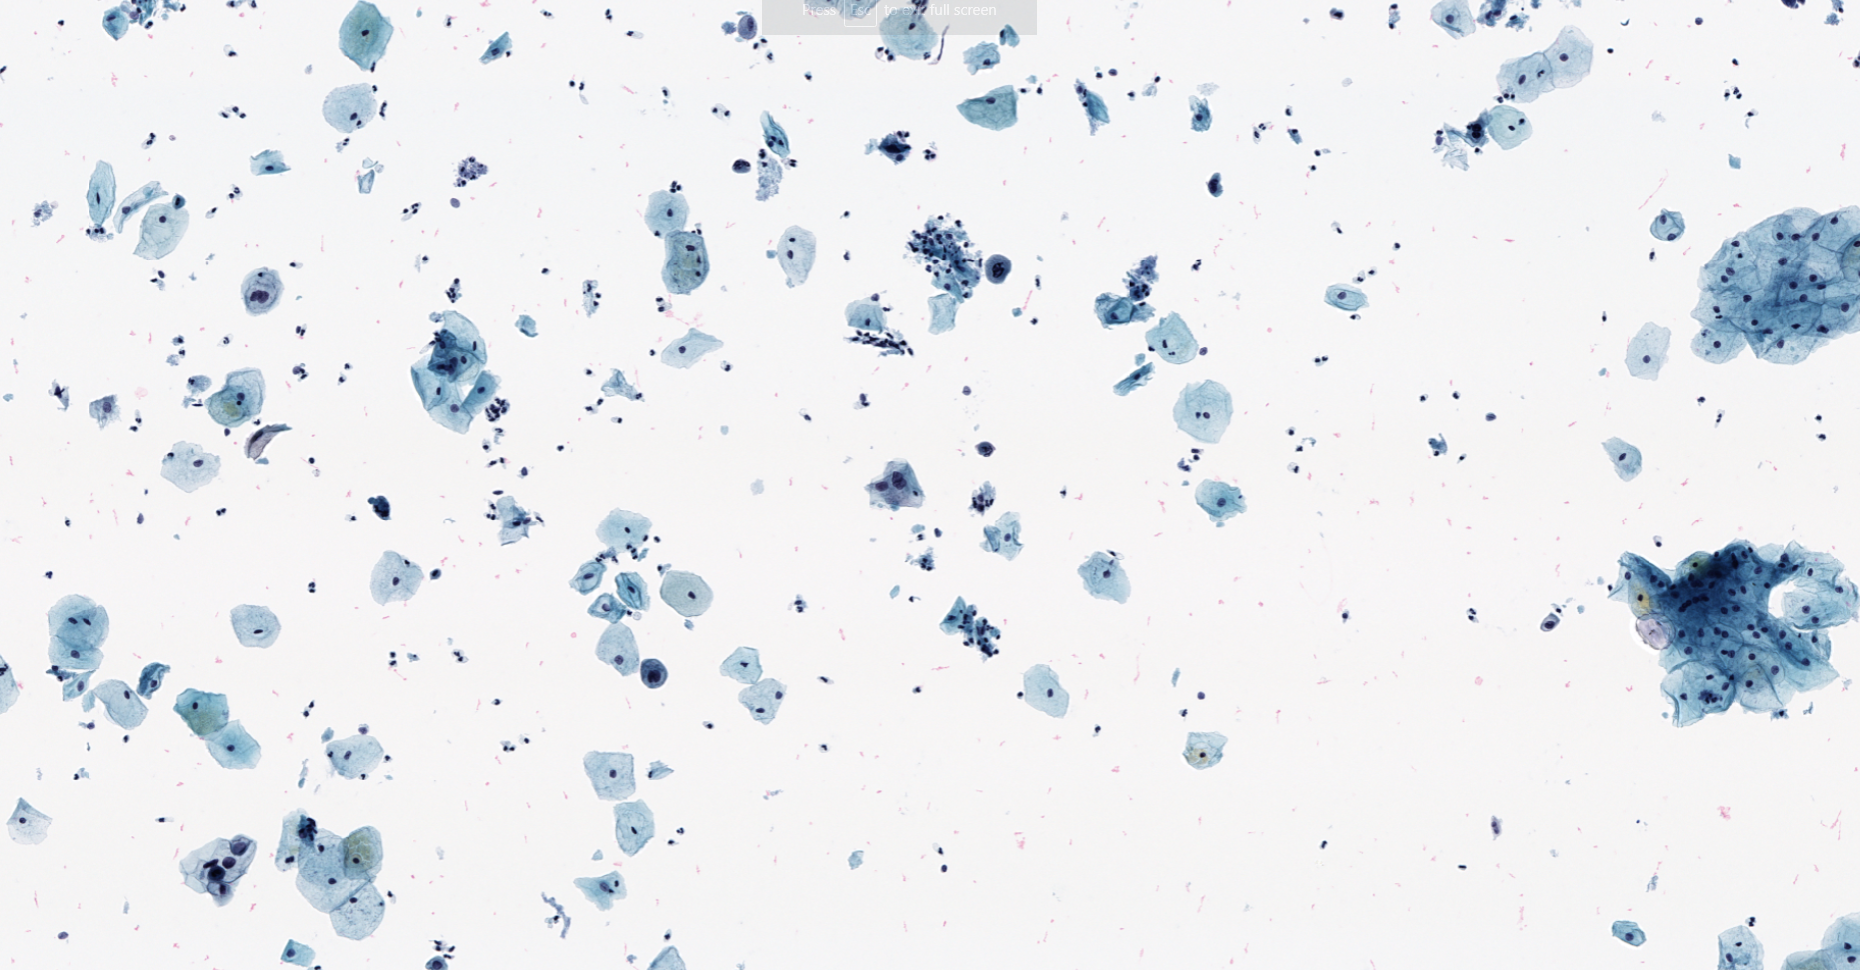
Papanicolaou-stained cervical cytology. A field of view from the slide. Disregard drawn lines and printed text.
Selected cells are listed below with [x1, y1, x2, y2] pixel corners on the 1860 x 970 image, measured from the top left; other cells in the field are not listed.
LSIL at [226, 257, 309, 324]
ASC-US at [629, 646, 674, 703]
LSIL at [819, 425, 955, 547]
Atypical squamous cells, cannot exclude HSIL (ASC-H) at [1186, 167, 1233, 213]